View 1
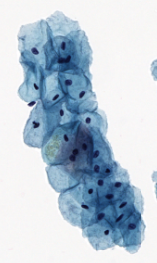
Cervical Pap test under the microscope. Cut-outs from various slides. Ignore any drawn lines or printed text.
The finding here is superficial squamous cell(s).
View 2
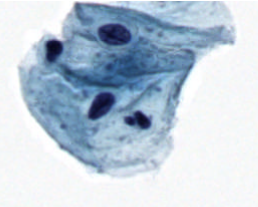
The finding here is intermediate squamous cell(s).
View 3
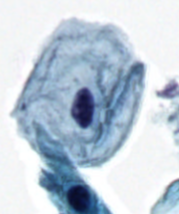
The finding here is intermediate squamous cell(s).
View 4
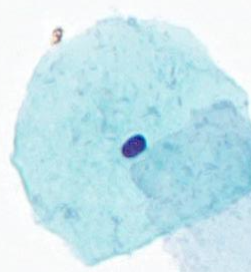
Read as superficial squamous cell(s).
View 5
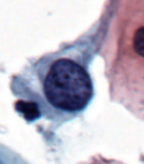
The finding here is high-grade squamous intraepithelial lesion (HSIL).
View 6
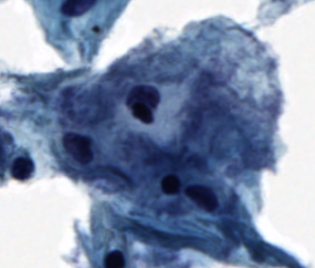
The finding here is Gardnerella vaginalis.
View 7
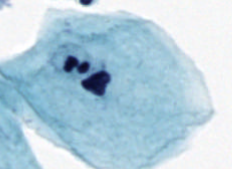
Seen here: superficial squamous cell(s) (category: normal cellular component).
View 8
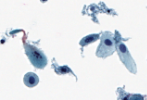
Squamous metaplasia.